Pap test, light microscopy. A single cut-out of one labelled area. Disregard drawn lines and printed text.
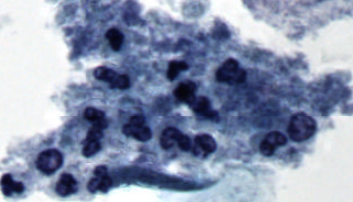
Read as polymorphonuclear neutrophil(s).